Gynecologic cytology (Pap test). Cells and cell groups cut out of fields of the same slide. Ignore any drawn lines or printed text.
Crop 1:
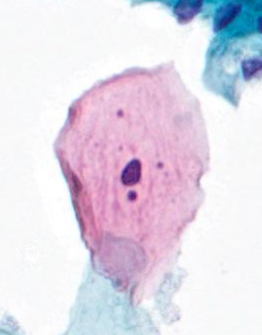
{"finding": "superficial squamous cell(s)", "category": "normal cellular component"}
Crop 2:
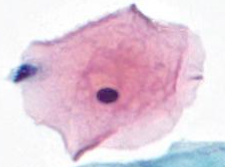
{"finding": "superficial squamous cell(s)", "category": "normal cellular component"}
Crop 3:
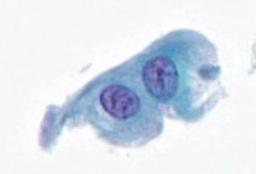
{"finding": "squamous metaplasia", "category": "non-neoplastic finding"}
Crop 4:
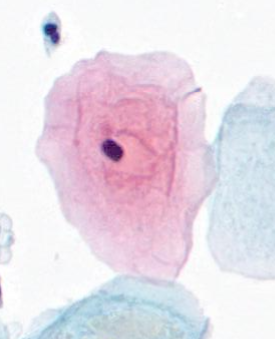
{"finding": "superficial squamous cell(s)", "category": "normal cellular component"}
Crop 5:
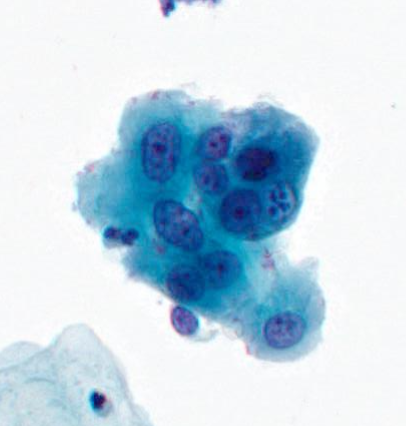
{"finding": "squamous cell(s) with repair", "category": "non-neoplastic finding"}
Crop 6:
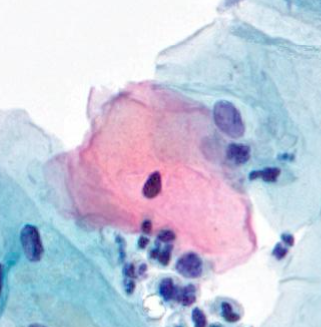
{"finding": "superficial squamous cell(s)", "category": "normal cellular component"}
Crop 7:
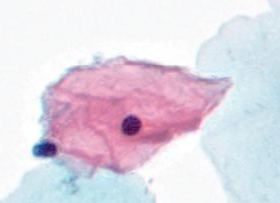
{"finding": "superficial squamous cell(s)", "category": "normal cellular component"}
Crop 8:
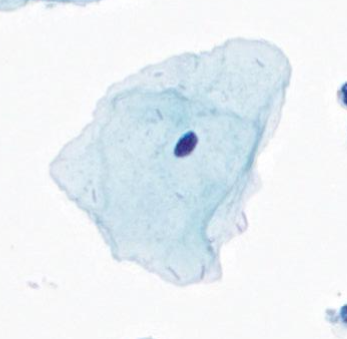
{"finding": "superficial squamous cell(s)", "category": "normal cellular component"}